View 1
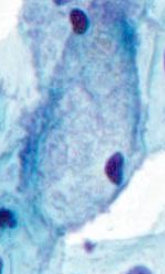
Cervical cytology, Papanicolaou stain.
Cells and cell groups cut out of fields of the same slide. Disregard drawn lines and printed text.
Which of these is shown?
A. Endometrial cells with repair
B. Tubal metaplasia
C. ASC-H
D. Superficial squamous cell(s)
D. Superficial squamous cell(s)
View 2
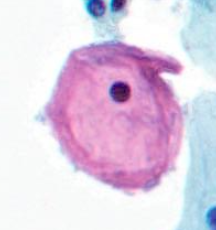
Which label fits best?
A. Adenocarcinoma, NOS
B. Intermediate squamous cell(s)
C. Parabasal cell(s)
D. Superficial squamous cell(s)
D. Superficial squamous cell(s)
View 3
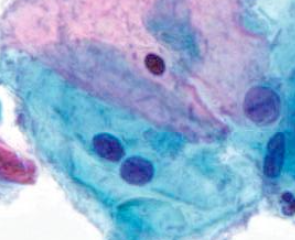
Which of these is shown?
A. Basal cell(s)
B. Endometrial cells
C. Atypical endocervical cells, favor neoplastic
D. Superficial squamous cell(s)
D. Superficial squamous cell(s)